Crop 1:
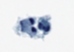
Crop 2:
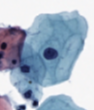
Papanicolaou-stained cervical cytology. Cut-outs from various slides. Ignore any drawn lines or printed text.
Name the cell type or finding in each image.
Crop 1: endocervical cell(s)
Crop 2: intermediate squamous cell(s)